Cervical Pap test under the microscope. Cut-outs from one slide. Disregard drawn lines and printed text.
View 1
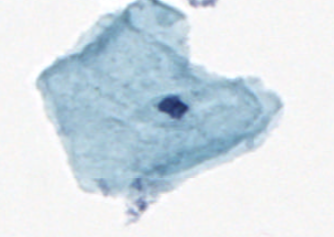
Read as intermediate squamous cell(s).
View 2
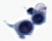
Read as atypical squamous cells, cannot exclude HSIL (ASC-H).
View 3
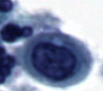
Read as basal cell(s).
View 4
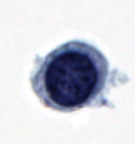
Atypical squamous cells, cannot exclude HSIL (ASC-H). Category: epithelial cell abnormality, squamous.
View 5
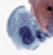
Low-grade squamous intraepithelial lesion (LSIL).